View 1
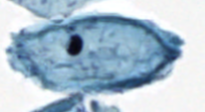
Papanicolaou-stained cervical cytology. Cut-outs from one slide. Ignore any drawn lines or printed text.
Interpretation: pregnancy-associated change.
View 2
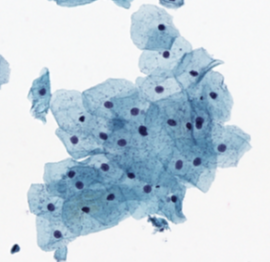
Intermediate squamous cell(s).
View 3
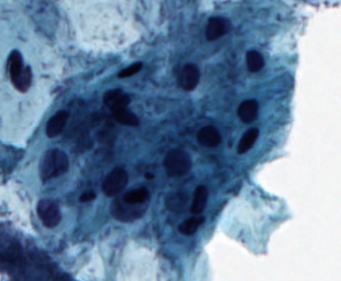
Parabasal cell(s).
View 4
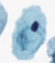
This shows intermediate squamous cell(s).
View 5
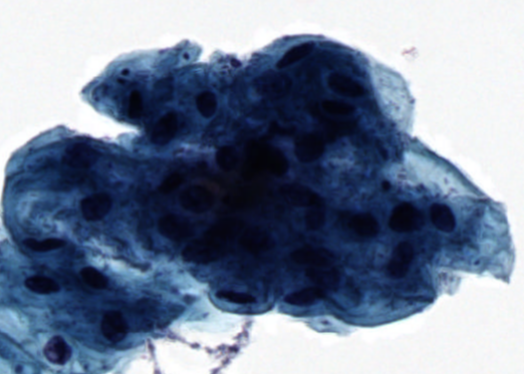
Read as parabasal cell(s).